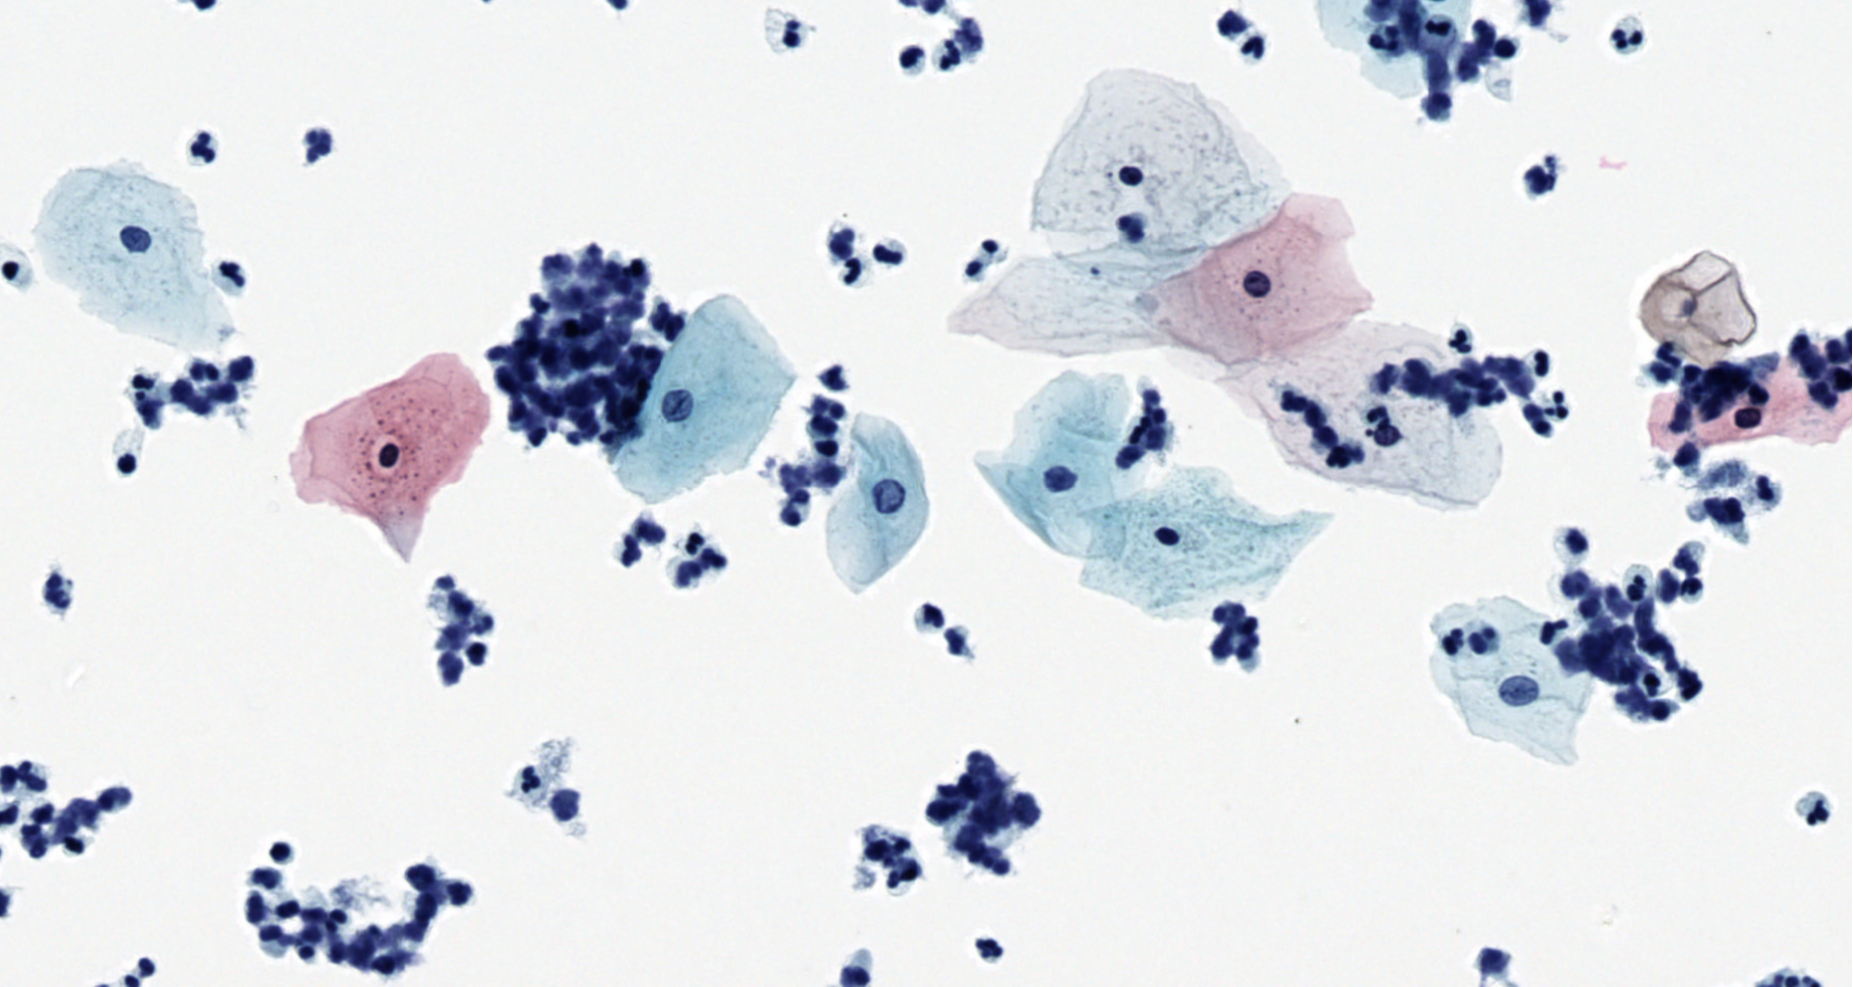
Cervical cytology, Papanicolaou stain.
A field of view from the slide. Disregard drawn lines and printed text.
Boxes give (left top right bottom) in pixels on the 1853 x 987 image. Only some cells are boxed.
Polymorphonuclear neutrophil(s) at (176 109 383 231)
Polymorphonuclear neutrophil(s) at (222 795 505 978)
Polymorphonuclear neutrophil(s) at (383 580 503 701)
Intermediate squamous cell(s) at (594 264 823 516)
Intermediate squamous cell(s) at (825 392 951 608)
Polymorphonuclear neutrophil(s) at (827 736 1069 937)
Polymorphonuclear neutrophil(s) at (862 0 997 87)
Superficial squamous cell(s) at (1015 22 1376 392)
Polymorphonuclear neutrophil(s) at (1607 0 1674 94)
Polymorphonuclear neutrophil(s) at (1611 455 1742 662)